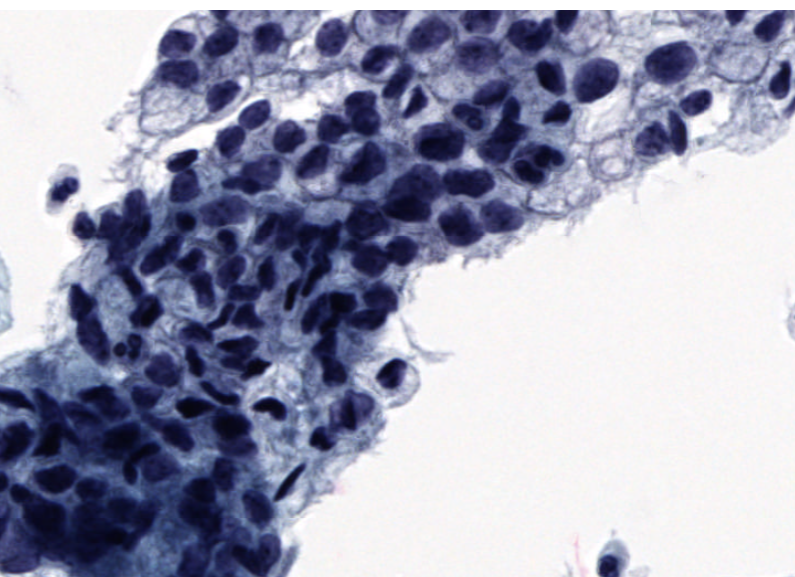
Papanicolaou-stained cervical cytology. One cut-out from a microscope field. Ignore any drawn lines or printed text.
Read as endocervical glandular cell(s).